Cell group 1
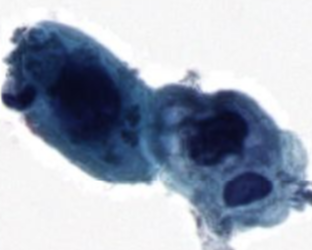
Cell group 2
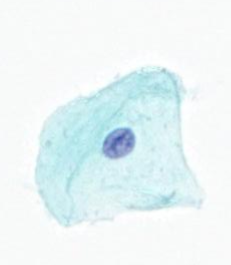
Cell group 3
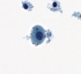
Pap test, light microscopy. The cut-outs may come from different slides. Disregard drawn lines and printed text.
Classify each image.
Cell group 1: HSIL
Cell group 2: intermediate squamous cell(s)
Cell group 3: parabasal cell(s)